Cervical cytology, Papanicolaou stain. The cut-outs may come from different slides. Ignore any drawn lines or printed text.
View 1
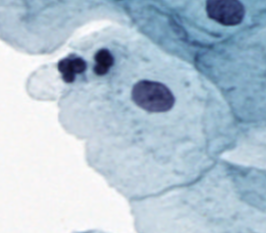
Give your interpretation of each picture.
Seen here: intermediate squamous cell(s) (category: normal cellular component).
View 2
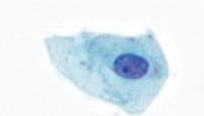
Seen here: ASC-US (category: epithelial cell abnormality, squamous).
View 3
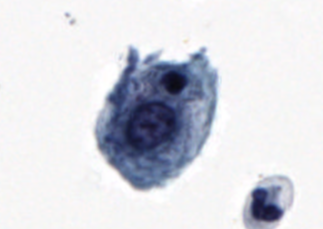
Squamous metaplasia. Category: non-neoplastic finding.
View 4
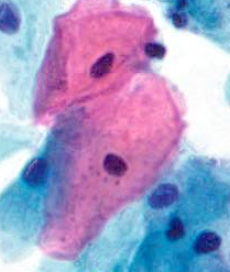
Interpretation: superficial squamous cell(s).
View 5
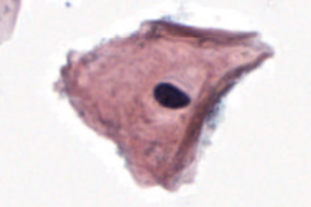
Superficial squamous cell(s).
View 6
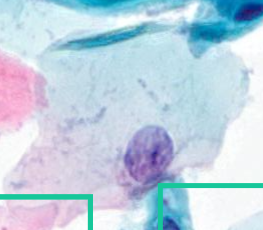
Read as ASC-US.
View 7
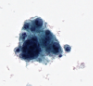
Read as HSIL.
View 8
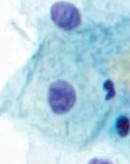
This shows intermediate squamous cell(s).